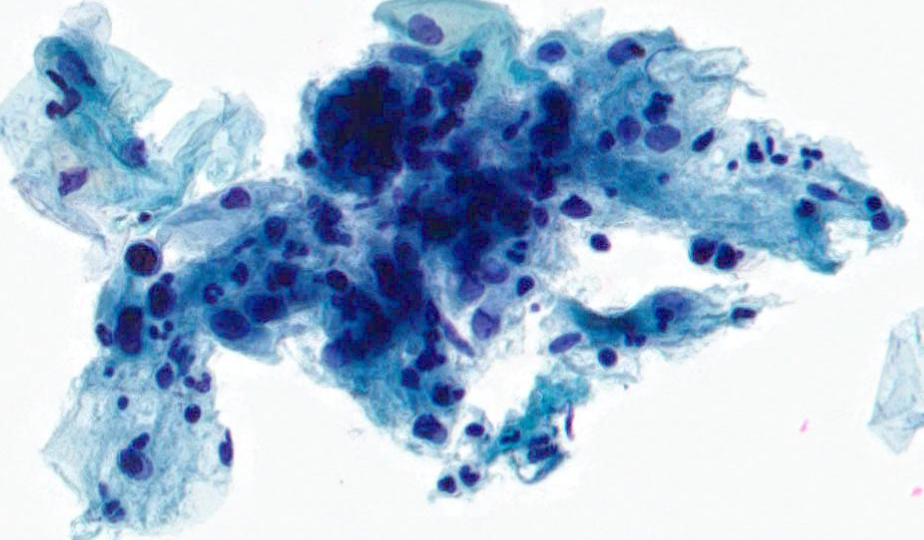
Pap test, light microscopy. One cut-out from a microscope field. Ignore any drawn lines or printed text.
Interpretation: atypical endocervical cells, favor neoplastic.